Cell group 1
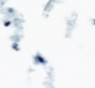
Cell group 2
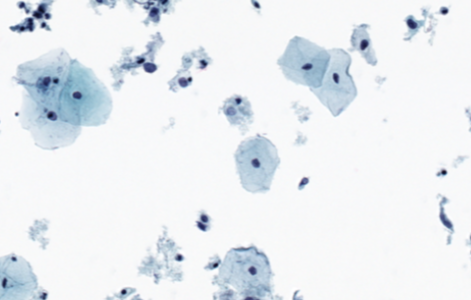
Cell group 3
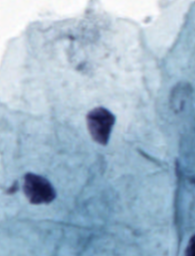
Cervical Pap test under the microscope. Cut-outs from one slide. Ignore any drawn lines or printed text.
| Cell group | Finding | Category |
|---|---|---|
| 1 | neutrophil(s) | - |
| 2 | superficial squamous cell(s) | normal cellular component |
| 3 | intermediate squamous cell(s) | normal cellular component |